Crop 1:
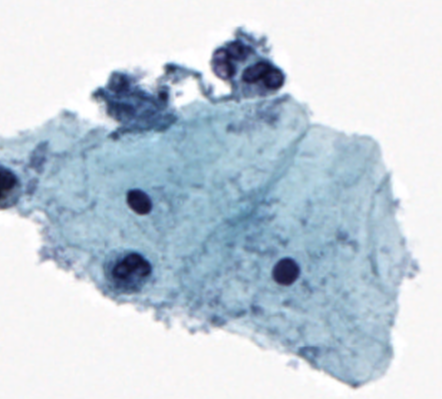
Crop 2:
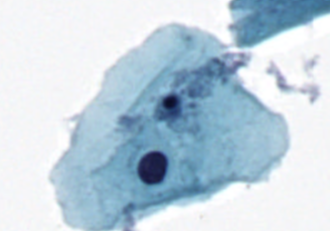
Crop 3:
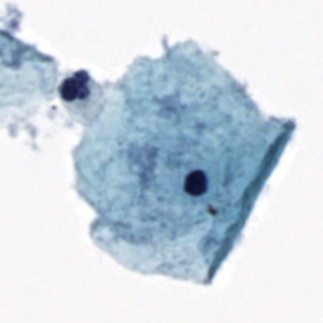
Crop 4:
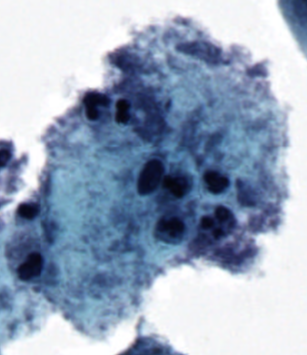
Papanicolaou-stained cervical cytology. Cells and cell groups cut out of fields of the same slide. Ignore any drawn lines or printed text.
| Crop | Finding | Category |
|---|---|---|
| 1 | superficial squamous cell(s) | normal cellular component |
| 2 | intermediate squamous cell(s) | normal cellular component |
| 3 | superficial squamous cell(s) | normal cellular component |
| 4 | Gardnerella vaginalis | organism |